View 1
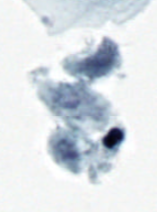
Gynecologic cytology (Pap test).
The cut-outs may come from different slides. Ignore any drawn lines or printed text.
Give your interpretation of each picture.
Read as Trichomonas vaginalis.
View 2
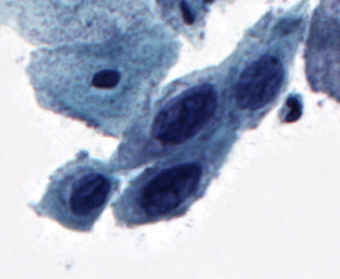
This shows ASC-H.
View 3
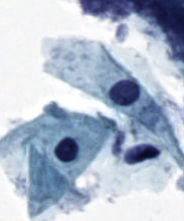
Read as intermediate squamous cell(s).
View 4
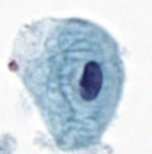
The finding here is intermediate squamous cell(s).
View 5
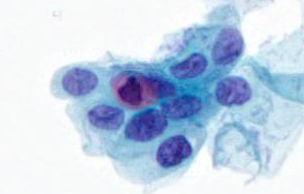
LSIL.